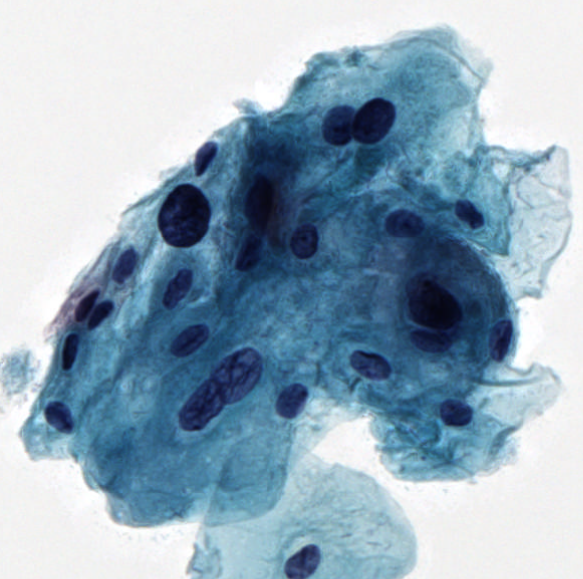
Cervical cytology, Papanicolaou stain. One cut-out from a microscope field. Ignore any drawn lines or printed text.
The finding here is LSIL.